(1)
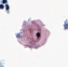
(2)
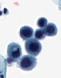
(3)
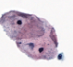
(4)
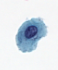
Pap test, light microscopy.
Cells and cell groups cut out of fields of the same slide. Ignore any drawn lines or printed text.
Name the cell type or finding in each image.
Image 1: superficial squamous cell(s)
Image 2: ASC-H
Image 3: superficial squamous cell(s)
Image 4: LSIL